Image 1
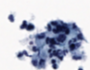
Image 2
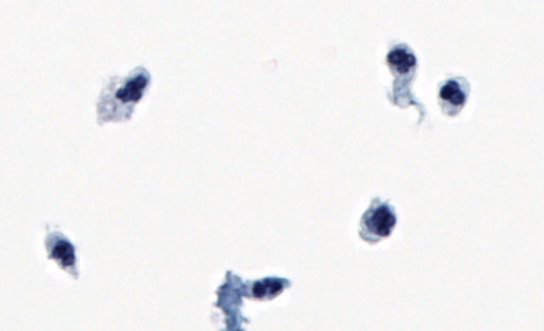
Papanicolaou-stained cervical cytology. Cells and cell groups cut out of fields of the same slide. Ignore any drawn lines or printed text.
Image 1: neutrophil(s)
Image 2: neutrophil(s)